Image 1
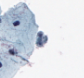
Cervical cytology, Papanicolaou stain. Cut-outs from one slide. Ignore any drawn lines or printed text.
Trichomonas vaginalis.
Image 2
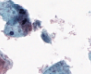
Trichomonas vaginalis. Category: organism.